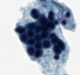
Pap test, light microscopy.
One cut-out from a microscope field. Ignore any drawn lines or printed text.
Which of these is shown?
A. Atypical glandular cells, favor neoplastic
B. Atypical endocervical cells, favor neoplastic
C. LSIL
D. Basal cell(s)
D. Basal cell(s)